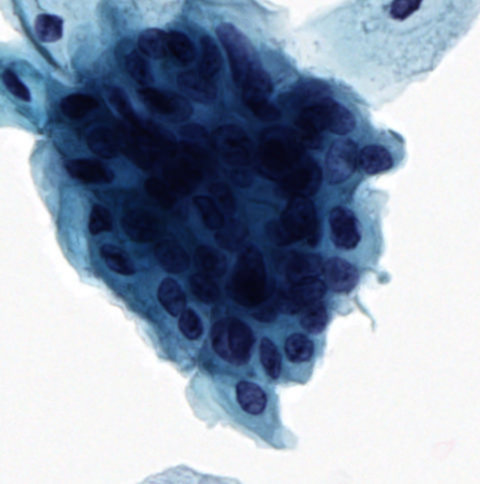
Cervical cytology, Papanicolaou stain.
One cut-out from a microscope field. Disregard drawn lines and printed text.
Finding: squamous metaplasia
Category: non-neoplastic finding